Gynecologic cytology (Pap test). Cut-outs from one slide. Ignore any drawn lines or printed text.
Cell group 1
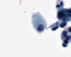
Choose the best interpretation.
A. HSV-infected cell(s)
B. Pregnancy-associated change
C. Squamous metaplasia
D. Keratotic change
C. Squamous metaplasia
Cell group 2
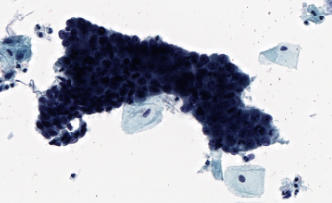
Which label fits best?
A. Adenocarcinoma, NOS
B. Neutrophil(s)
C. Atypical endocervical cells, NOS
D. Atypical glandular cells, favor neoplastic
D. Atypical glandular cells, favor neoplastic
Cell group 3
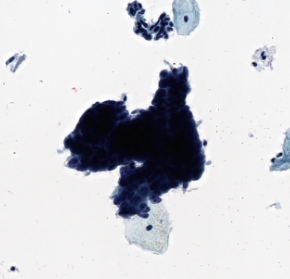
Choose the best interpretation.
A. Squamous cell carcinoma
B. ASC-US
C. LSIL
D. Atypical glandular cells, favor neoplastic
D. Atypical glandular cells, favor neoplastic